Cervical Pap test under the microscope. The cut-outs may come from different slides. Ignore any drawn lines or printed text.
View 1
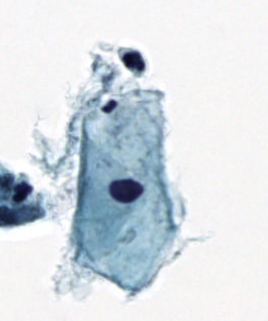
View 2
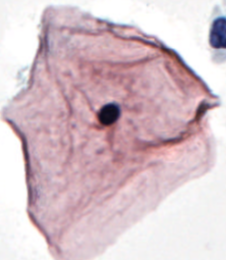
View 1: intermediate squamous cell(s)
View 2: superficial squamous cell(s)